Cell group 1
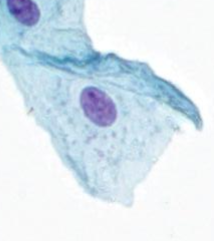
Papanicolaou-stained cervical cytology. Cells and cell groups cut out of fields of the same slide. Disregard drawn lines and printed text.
Interpretation: intermediate squamous cell(s).
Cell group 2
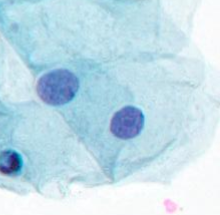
Seen here: intermediate squamous cell(s) (category: normal cellular component).
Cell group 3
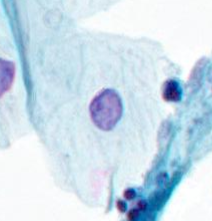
The finding here is intermediate squamous cell(s).
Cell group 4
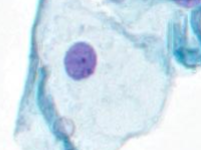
The finding here is intermediate squamous cell(s).
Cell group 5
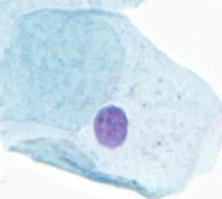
The finding here is intermediate squamous cell(s).